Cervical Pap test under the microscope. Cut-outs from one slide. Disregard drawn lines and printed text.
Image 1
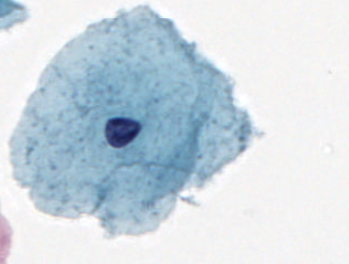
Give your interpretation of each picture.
Seen here: intermediate squamous cell(s) (category: normal cellular component).
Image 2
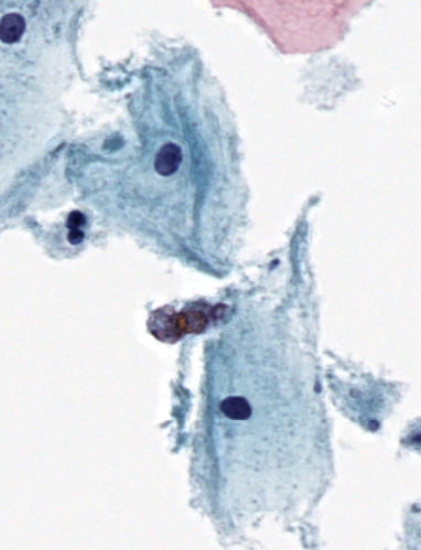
Read as Gardnerella vaginalis.
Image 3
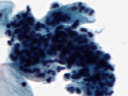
Polymorphonuclear neutrophil(s).
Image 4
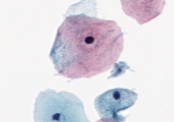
Interpretation: Gardnerella vaginalis.
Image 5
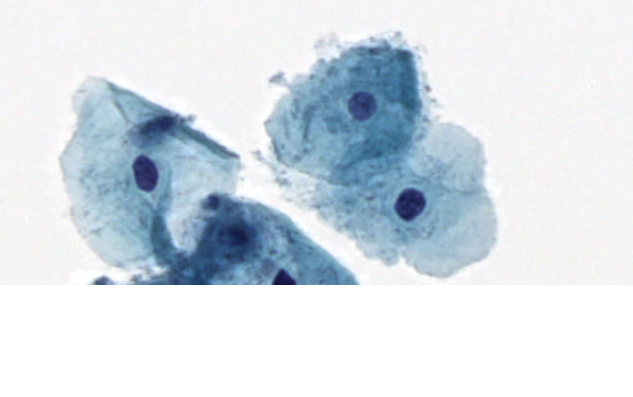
Gardnerella vaginalis. Category: organism.
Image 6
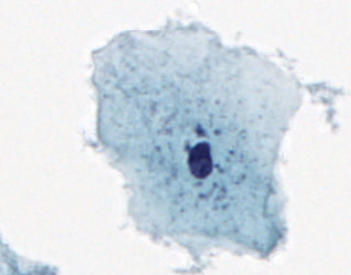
Interpretation: superficial squamous cell(s).
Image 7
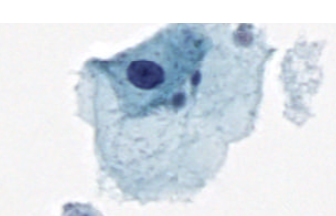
Seen here: intermediate squamous cell(s) (category: normal cellular component).
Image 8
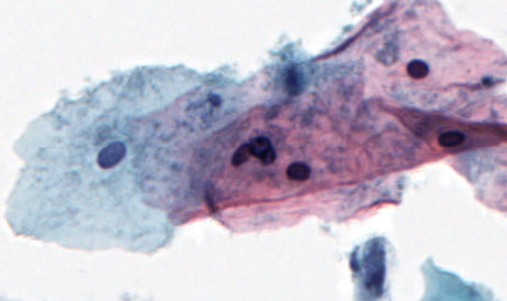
Seen here: Gardnerella vaginalis (category: organism).